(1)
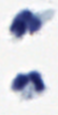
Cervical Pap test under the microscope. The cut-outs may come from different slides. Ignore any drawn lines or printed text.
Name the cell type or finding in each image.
Neutrophil(s).
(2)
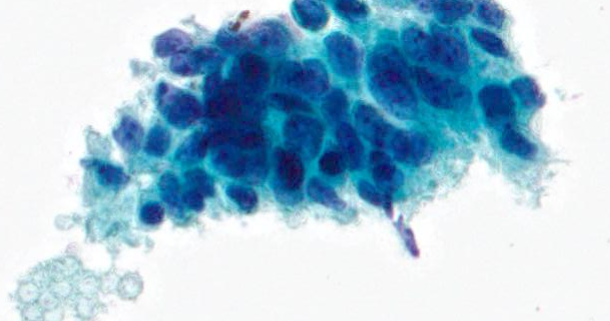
High-grade squamous intraepithelial lesion (HSIL).
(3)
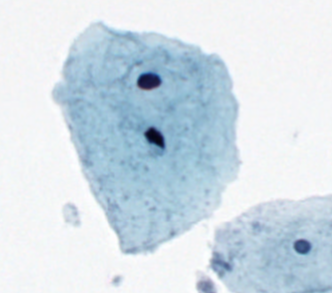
The finding here is superficial squamous cell(s).